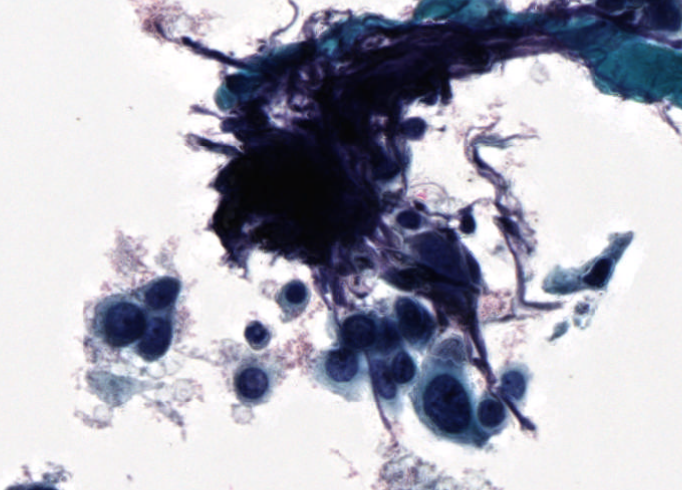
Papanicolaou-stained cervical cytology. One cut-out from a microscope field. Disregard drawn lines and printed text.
Finding: squamous cell carcinoma (SCC)
Category: epithelial cell abnormality, squamous